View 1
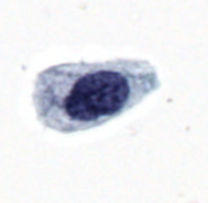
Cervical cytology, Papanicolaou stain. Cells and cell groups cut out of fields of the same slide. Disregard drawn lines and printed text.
{"finding": "HSIL", "category": "epithelial cell abnormality, squamous"}
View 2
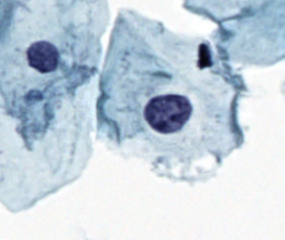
{"finding": "ASC-US", "category": "epithelial cell abnormality, squamous"}
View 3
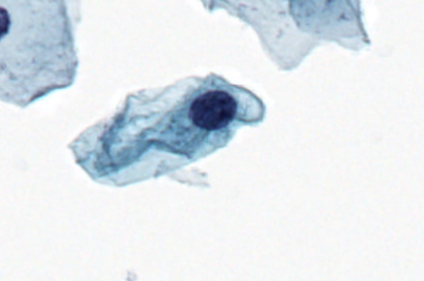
{"finding": "ASC-US", "category": "epithelial cell abnormality, squamous"}
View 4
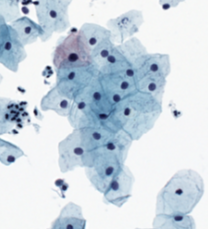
{"finding": "intermediate squamous cell(s)", "category": "normal cellular component"}
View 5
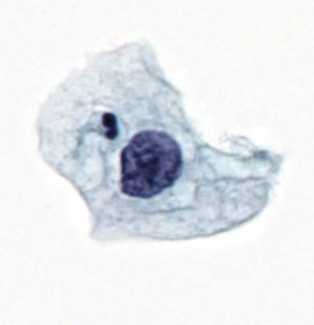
{"finding": "ASC-US", "category": "epithelial cell abnormality, squamous"}
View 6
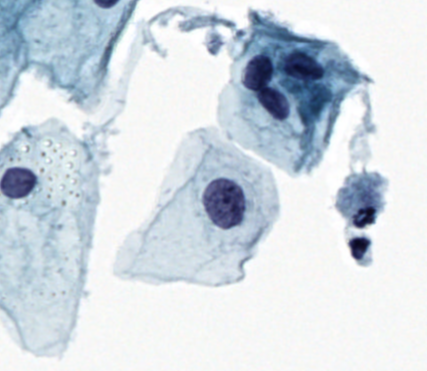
{"finding": "ASC-US", "category": "epithelial cell abnormality, squamous"}